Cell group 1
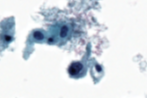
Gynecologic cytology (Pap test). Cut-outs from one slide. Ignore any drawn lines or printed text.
Read as atypical endocervical cells, NOS.
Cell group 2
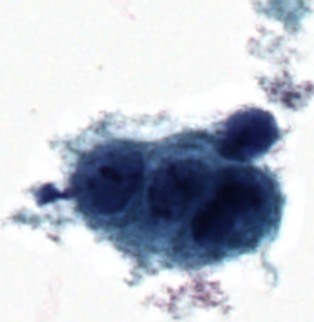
Atypical endocervical cells, NOS. Category: epithelial cell abnormality, glandular.